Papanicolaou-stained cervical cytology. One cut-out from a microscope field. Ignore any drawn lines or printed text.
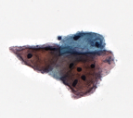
The finding here is superficial squamous cell(s).